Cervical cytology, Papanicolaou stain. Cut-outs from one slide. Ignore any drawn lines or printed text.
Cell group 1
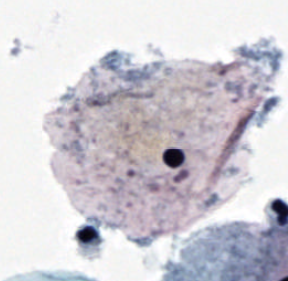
Seen here: superficial squamous cell(s) (category: normal cellular component).
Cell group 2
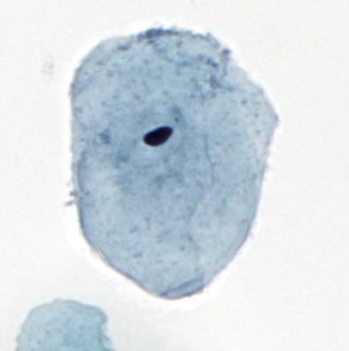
Interpretation: superficial squamous cell(s).
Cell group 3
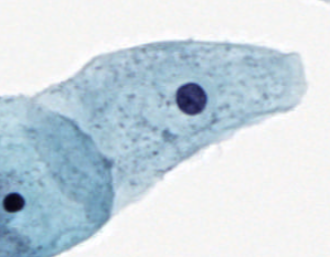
Intermediate squamous cell(s).
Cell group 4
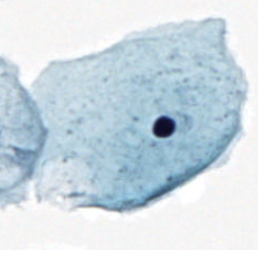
Seen here: superficial squamous cell(s) (category: normal cellular component).
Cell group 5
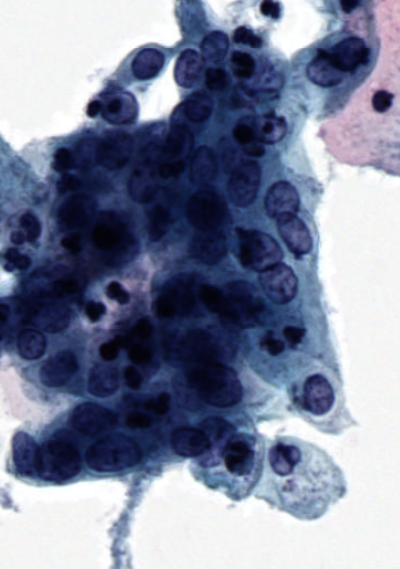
Read as HSIL.
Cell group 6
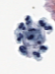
Interpretation: polymorphonuclear neutrophil(s).
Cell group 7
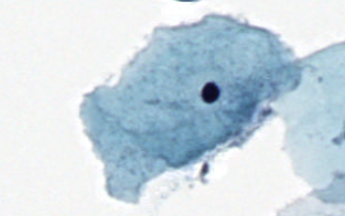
Superficial squamous cell(s).
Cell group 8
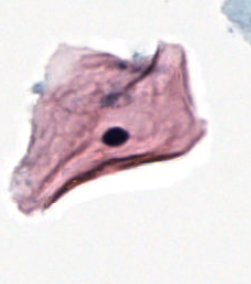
Interpretation: superficial squamous cell(s).